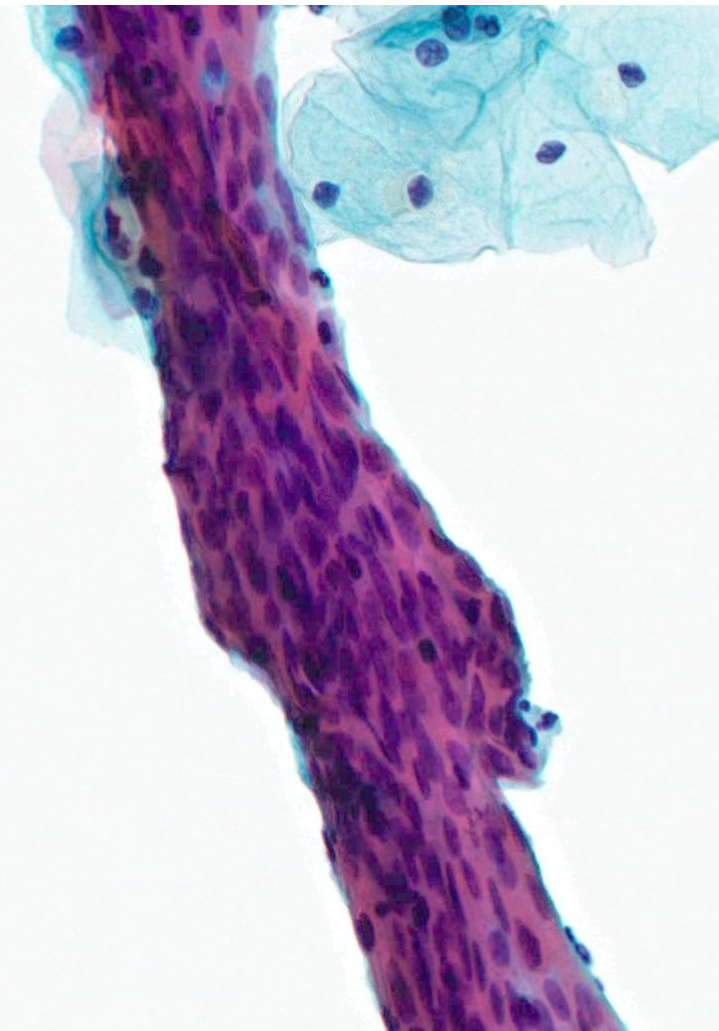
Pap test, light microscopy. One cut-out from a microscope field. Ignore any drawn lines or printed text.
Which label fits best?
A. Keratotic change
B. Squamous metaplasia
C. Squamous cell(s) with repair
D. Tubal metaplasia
B. Squamous metaplasia